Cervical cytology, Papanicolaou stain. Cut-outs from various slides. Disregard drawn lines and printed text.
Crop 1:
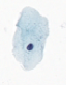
Intermediate squamous cell(s). Category: normal cellular component.
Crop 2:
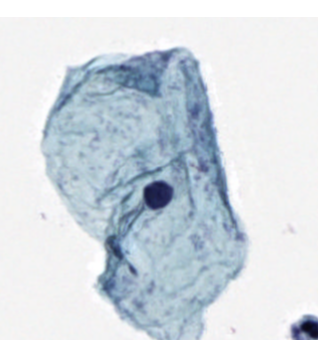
Intermediate squamous cell(s). Category: normal cellular component.
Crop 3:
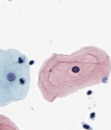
Read as superficial squamous cell(s).
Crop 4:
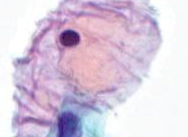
Interpretation: superficial squamous cell(s).
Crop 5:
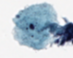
The finding here is superficial squamous cell(s).